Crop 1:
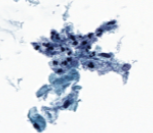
Cervical Pap test under the microscope.
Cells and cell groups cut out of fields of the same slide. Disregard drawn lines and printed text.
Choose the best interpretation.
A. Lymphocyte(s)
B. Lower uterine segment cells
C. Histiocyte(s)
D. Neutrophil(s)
D. Neutrophil(s)
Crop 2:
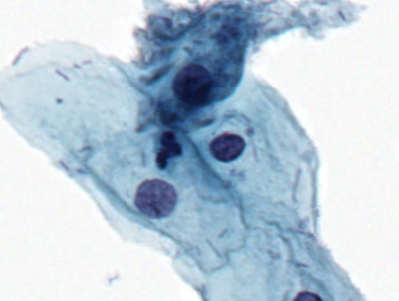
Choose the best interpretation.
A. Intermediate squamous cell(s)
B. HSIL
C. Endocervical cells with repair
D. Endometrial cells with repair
A. Intermediate squamous cell(s)
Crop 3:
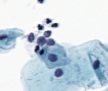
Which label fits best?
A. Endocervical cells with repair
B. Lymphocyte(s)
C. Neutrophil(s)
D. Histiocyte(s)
C. Neutrophil(s)